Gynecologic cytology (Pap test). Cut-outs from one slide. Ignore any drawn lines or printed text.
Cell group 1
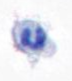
This shows neutrophil(s).
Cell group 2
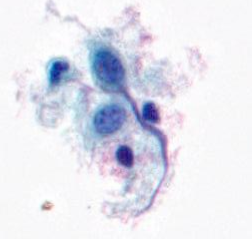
This shows HSIL.
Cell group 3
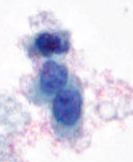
HSIL. Category: epithelial cell abnormality, squamous.
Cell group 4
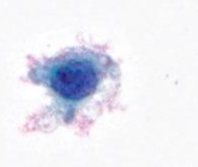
Interpretation: HSIL.
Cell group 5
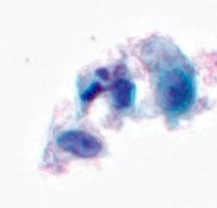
The finding here is HSIL.
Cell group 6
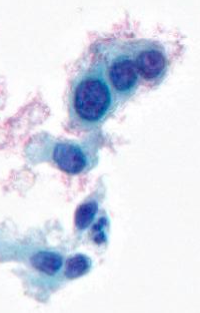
HSIL.